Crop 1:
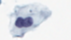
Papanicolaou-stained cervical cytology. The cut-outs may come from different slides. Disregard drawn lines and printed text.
Interpretation: atypical squamous cells of undetermined significance (ASC-US).
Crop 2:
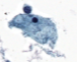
The finding here is Gardnerella vaginalis.
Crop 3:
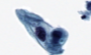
Interpretation: HSIL.
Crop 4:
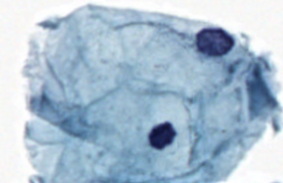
Interpretation: superficial squamous cell(s).
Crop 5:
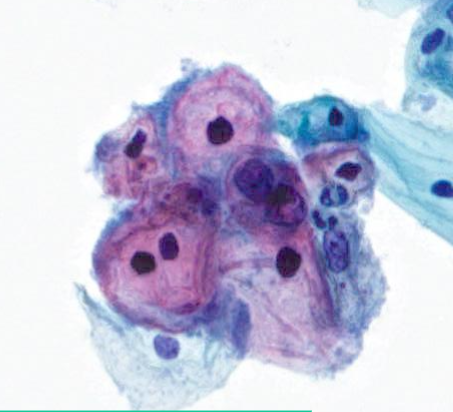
LSIL. Category: epithelial cell abnormality, squamous.
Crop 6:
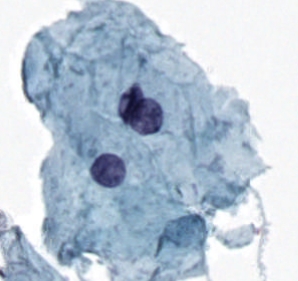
Superficial squamous cell(s). Category: normal cellular component.